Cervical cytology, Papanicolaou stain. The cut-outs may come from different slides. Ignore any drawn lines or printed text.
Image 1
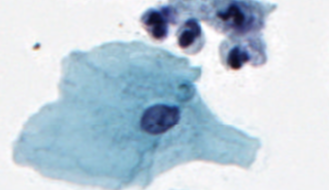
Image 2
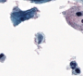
Image 1: intermediate squamous cell(s)
Image 2: Trichomonas vaginalis